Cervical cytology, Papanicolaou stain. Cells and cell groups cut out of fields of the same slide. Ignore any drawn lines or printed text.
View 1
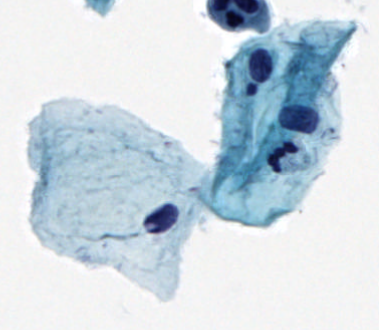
Intermediate squamous cell(s).
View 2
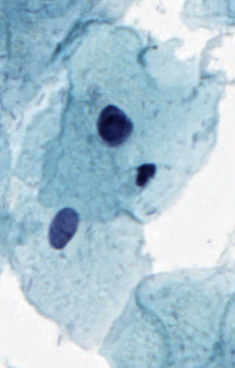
This shows intermediate squamous cell(s).
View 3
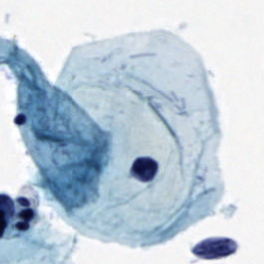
The finding here is superficial squamous cell(s).
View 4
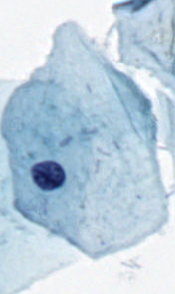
This shows intermediate squamous cell(s).
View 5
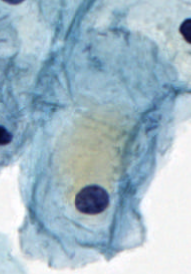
The finding here is intermediate squamous cell(s).